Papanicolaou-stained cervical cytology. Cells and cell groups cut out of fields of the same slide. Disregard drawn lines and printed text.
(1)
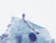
Finding: Candida spp.
Category: organism
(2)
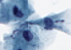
Finding: Candida spp.
Category: organism
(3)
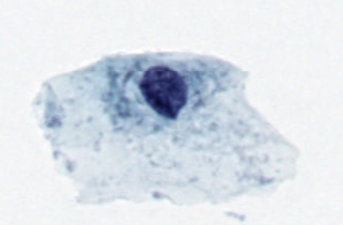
Finding: intermediate squamous cell(s)
Category: normal cellular component
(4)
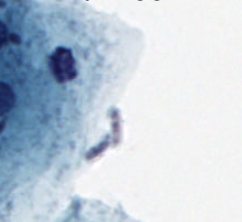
Finding: Candida spp.
Category: organism
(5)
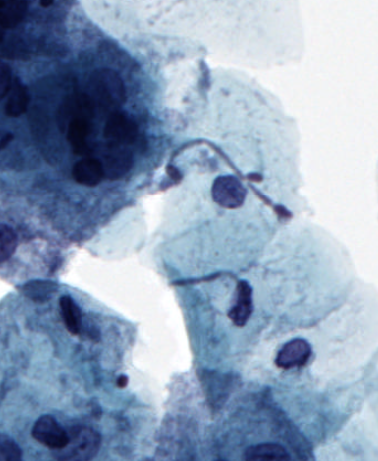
Finding: Candida spp.
Category: organism
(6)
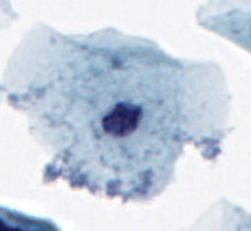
Finding: intermediate squamous cell(s)
Category: normal cellular component